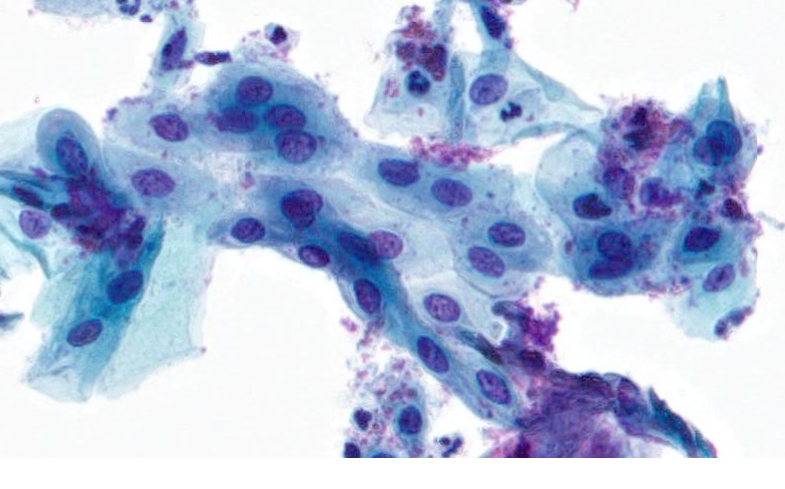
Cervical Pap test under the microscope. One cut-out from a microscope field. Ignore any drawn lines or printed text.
ASC-H.